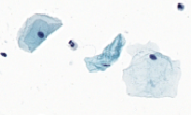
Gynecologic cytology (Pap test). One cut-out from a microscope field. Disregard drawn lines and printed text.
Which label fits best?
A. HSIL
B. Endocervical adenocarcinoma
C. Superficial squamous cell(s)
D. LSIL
C. Superficial squamous cell(s)